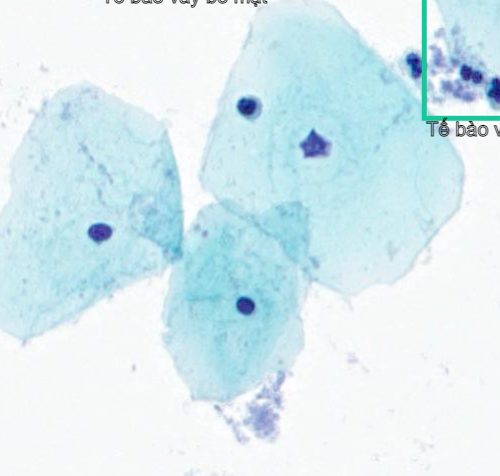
Gynecologic cytology (Pap test).
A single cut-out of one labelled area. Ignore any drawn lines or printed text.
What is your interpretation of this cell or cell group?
Superficial squamous cell(s).